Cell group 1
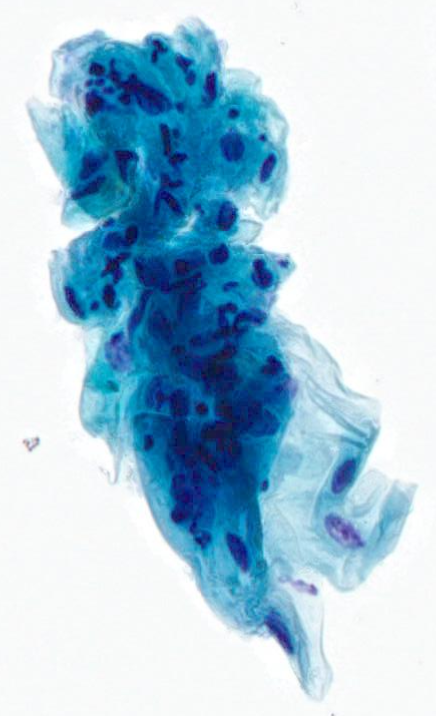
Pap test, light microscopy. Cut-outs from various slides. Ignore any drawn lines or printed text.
Finding: ASC-US
Category: epithelial cell abnormality, squamous
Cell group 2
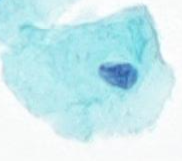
Finding: intermediate squamous cell(s)
Category: normal cellular component
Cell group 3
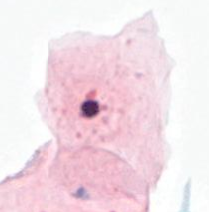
Finding: superficial squamous cell(s)
Category: normal cellular component